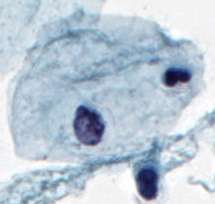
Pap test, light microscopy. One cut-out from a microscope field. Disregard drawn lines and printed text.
Finding: intermediate squamous cell(s)
Category: normal cellular component